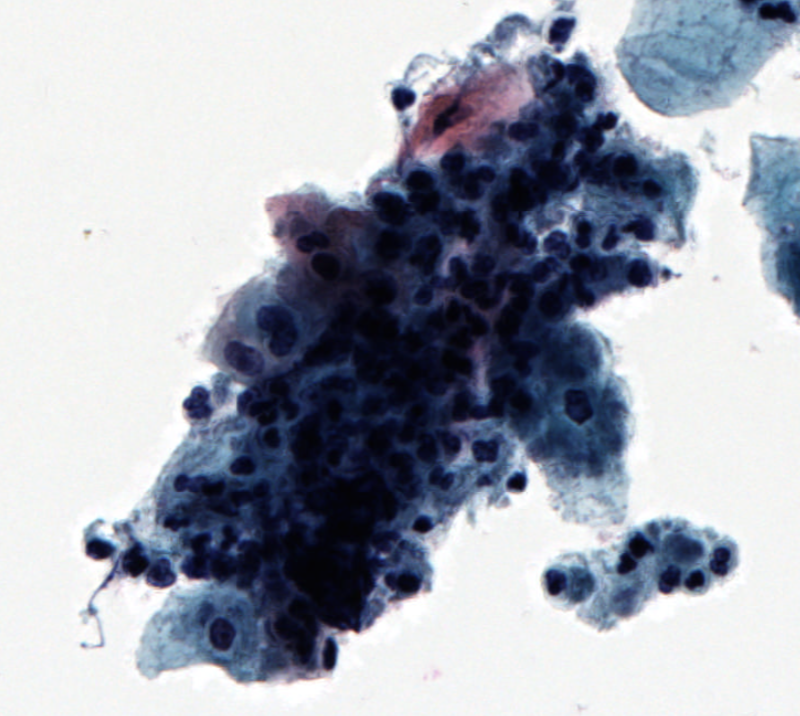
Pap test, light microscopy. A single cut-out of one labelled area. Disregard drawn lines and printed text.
Squamous cell(s) with repair. Category: non-neoplastic finding.